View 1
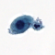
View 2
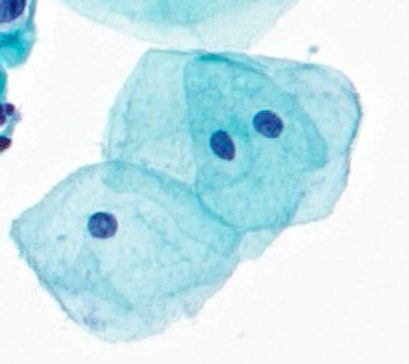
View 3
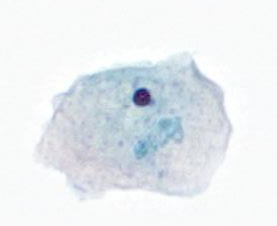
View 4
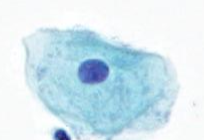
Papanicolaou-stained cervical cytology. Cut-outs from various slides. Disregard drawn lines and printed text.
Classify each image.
View 1: parabasal cell(s)
View 2: intermediate squamous cell(s)
View 3: superficial squamous cell(s)
View 4: intermediate squamous cell(s)